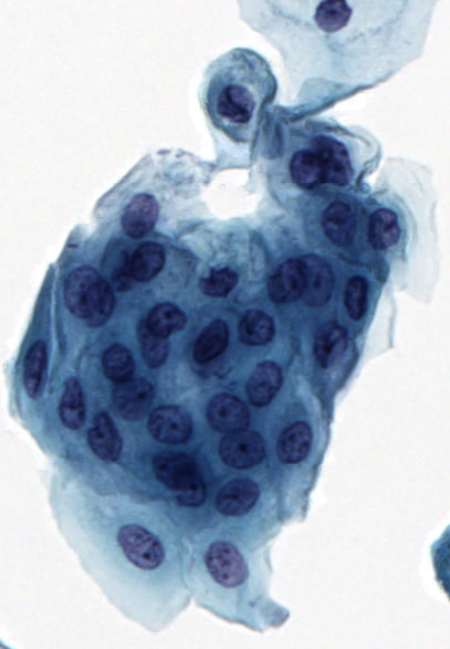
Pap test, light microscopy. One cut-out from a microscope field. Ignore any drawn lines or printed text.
Finding: squamous metaplasia
Category: non-neoplastic finding